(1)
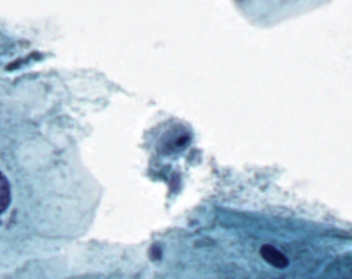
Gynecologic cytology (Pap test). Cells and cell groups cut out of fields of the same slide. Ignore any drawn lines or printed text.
Trichomonas vaginalis. Category: organism.
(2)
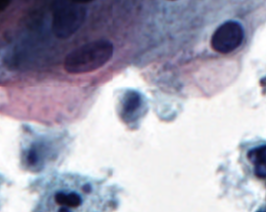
Read as Trichomonas vaginalis.
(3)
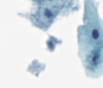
Seen here: Trichomonas vaginalis (category: organism).
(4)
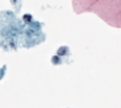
Trichomonas vaginalis. Category: organism.
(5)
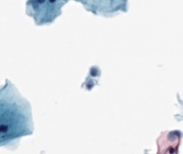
Interpretation: Trichomonas vaginalis.
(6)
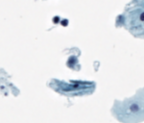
Trichomonas vaginalis.